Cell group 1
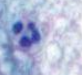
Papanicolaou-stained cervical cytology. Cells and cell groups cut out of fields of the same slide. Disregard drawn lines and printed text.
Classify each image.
The finding here is neutrophil(s).
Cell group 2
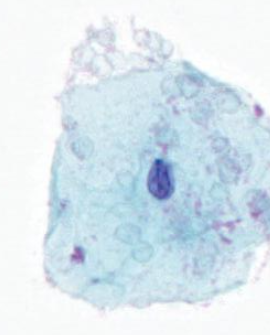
Intermediate squamous cell(s). Category: normal cellular component.
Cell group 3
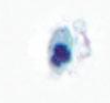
The finding here is neutrophil(s).
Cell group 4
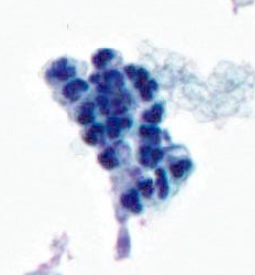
This shows neutrophil(s).
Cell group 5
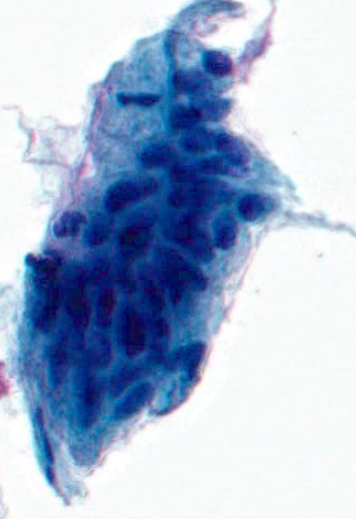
Squamous metaplasia.
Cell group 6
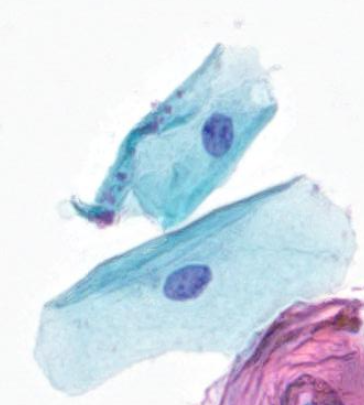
Interpretation: intermediate squamous cell(s).